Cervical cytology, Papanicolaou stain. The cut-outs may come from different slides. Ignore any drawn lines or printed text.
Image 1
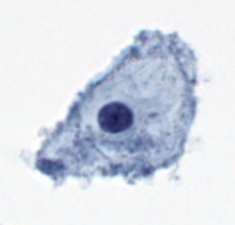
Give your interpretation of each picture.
Intermediate squamous cell(s).
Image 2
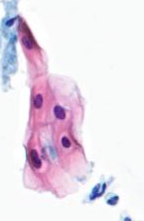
Read as atypical squamous cells of undetermined significance (ASC-US).
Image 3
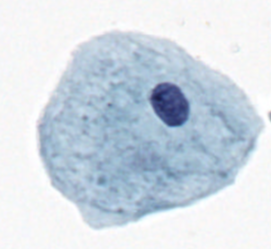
Read as intermediate squamous cell(s).
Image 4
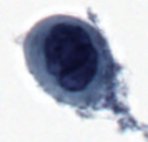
This shows HSIL.